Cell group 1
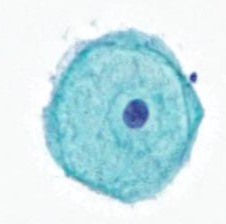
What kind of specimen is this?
Gynecologic cytology (Pap test).
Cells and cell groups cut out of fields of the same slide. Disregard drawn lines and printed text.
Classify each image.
The finding here is intermediate squamous cell(s).
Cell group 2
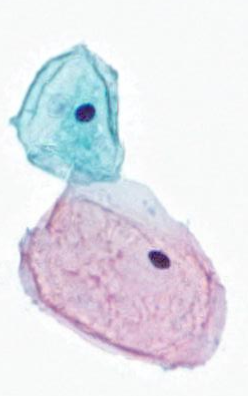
This shows superficial squamous cell(s).
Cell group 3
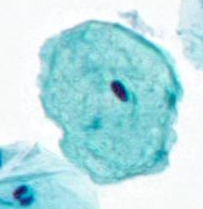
The finding here is superficial squamous cell(s).
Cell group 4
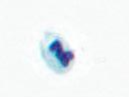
Polymorphonuclear neutrophil(s).
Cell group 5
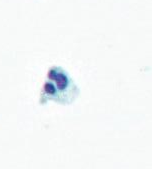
Read as polymorphonuclear neutrophil(s).
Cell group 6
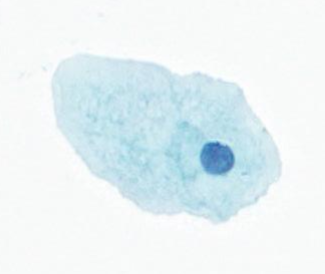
The finding here is intermediate squamous cell(s).